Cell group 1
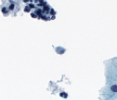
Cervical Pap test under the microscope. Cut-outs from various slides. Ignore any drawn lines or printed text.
This shows Trichomonas vaginalis.
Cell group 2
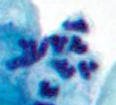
Read as polymorphonuclear neutrophil(s).
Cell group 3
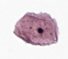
This shows superficial squamous cell(s).
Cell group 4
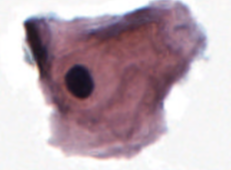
Seen here: superficial squamous cell(s) (category: normal cellular component).
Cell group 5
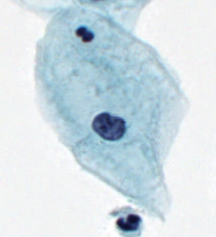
Intermediate squamous cell(s).